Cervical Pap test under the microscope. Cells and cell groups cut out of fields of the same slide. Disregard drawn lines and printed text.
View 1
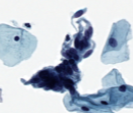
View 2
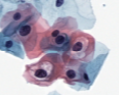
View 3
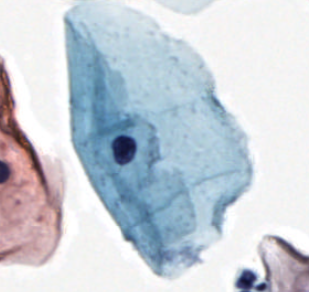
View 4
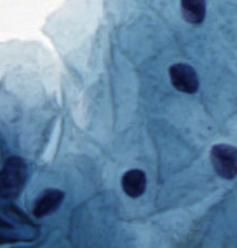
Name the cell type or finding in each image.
View 1: endocervical glandular cell(s)
View 2: LSIL
View 3: intermediate squamous cell(s)
View 4: intermediate squamous cell(s)